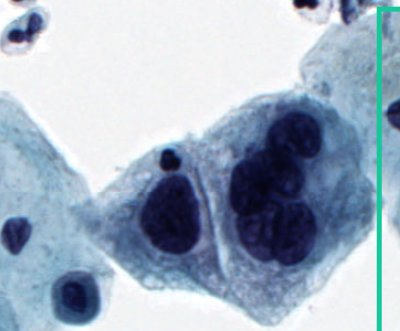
Cervical Pap test under the microscope.
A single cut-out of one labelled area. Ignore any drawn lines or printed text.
{"finding": "HSIL", "category": "epithelial cell abnormality, squamous"}